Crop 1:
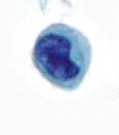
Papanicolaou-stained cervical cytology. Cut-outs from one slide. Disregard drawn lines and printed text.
Finding: HSIL
Category: epithelial cell abnormality, squamous
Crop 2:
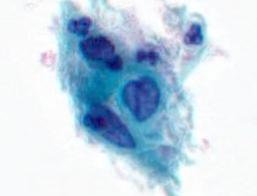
Finding: ASC-H
Category: epithelial cell abnormality, squamous
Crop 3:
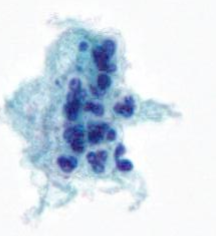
Finding: neutrophil(s)
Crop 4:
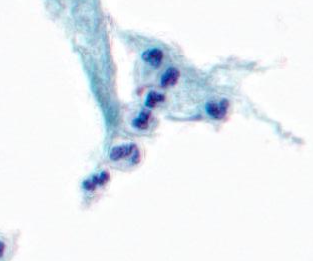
Finding: neutrophil(s)
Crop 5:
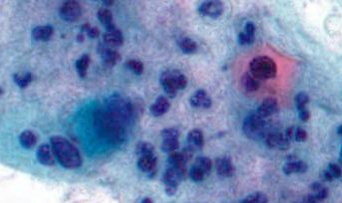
Finding: ASC-H
Category: epithelial cell abnormality, squamous